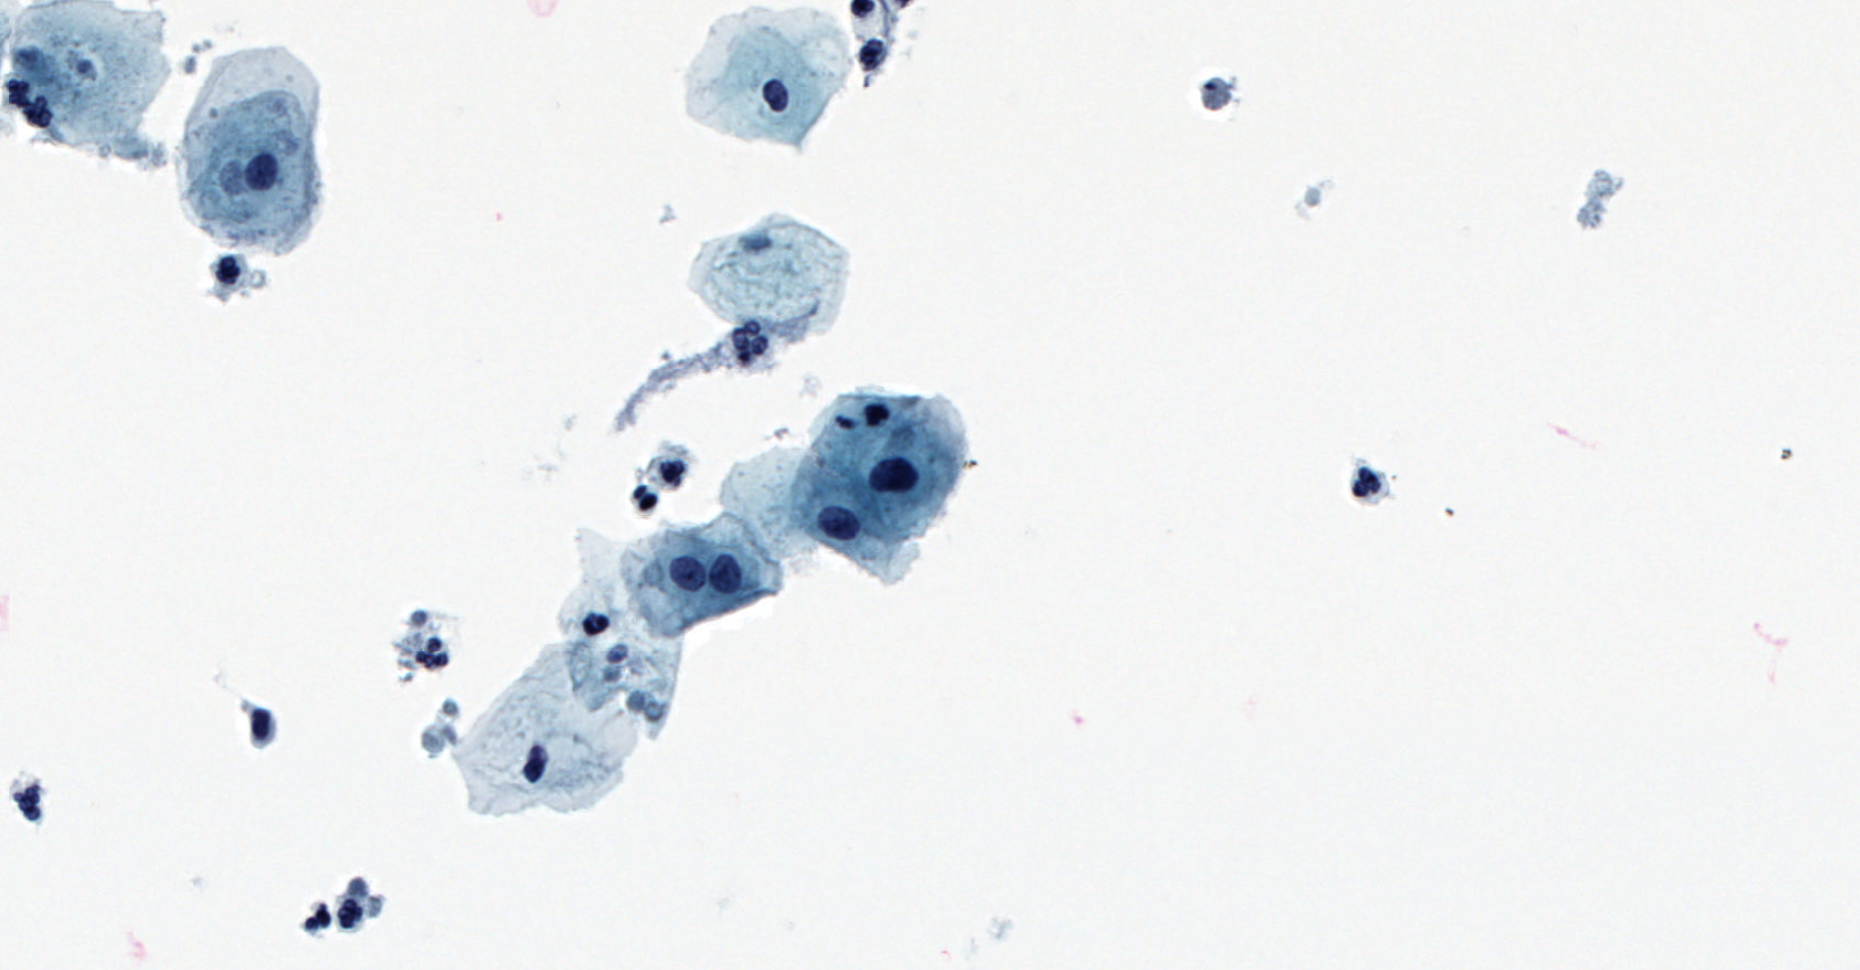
Cervical cytology, Papanicolaou stain.
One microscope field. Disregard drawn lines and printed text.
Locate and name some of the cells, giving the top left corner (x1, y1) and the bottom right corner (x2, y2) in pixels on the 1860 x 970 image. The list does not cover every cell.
- x1=96, y1=16, x2=400, y2=292: Gardnerella vaginalis (shift in flora suggestive of bacterial vaginosis)
- x1=441, y1=628, x2=723, y2=873: superficial squamous cell(s)
- x1=771, y1=381, x2=1029, y2=584: squamous cell(s) with repair